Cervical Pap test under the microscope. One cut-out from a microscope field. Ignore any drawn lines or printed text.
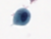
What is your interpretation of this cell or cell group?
Seen here: basal cell(s) (category: normal cellular component).